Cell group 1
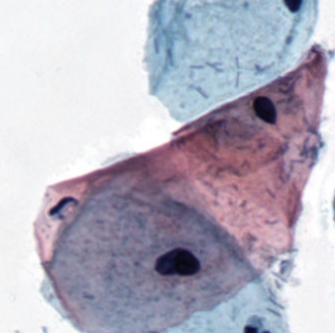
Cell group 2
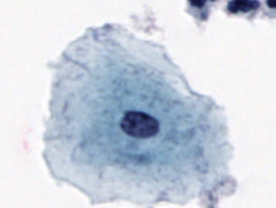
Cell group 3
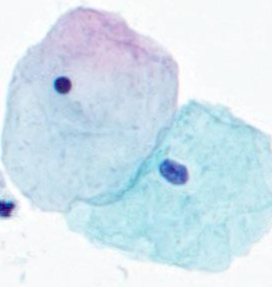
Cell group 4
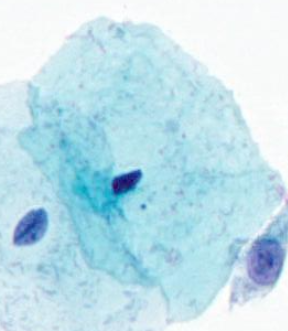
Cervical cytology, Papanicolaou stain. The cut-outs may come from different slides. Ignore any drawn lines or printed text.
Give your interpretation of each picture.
Cell group 1: superficial squamous cell(s)
Cell group 2: intermediate squamous cell(s)
Cell group 3: superficial squamous cell(s)
Cell group 4: superficial squamous cell(s)